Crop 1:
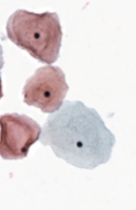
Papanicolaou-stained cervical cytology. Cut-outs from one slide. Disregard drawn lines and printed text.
Interpretation: superficial squamous cell(s).
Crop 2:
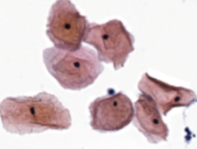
Interpretation: superficial squamous cell(s).
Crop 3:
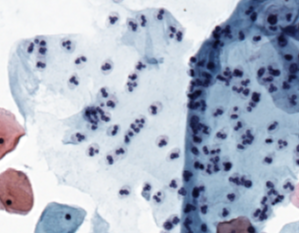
The finding here is polymorphonuclear neutrophil(s).
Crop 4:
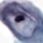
Atypical squamous cells of undetermined significance (ASC-US).
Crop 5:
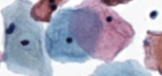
Superficial squamous cell(s).
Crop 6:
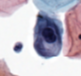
Low-grade squamous intraepithelial lesion (LSIL).
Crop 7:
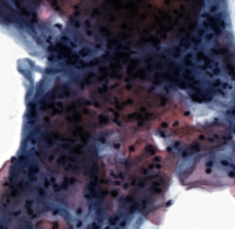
The finding here is polymorphonuclear neutrophil(s).
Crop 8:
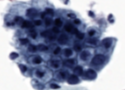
Seen here: endocervical cell(s) (category: normal cellular component).